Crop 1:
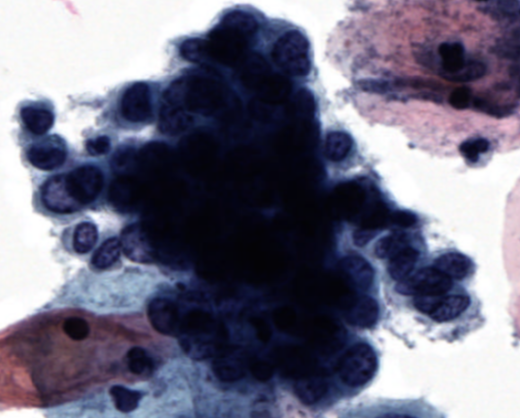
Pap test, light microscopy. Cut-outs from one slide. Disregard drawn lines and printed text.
Finding: endometrial cells
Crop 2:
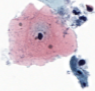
Finding: superficial squamous cell(s)
Category: normal cellular component
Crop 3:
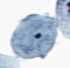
Finding: superficial squamous cell(s)
Category: normal cellular component